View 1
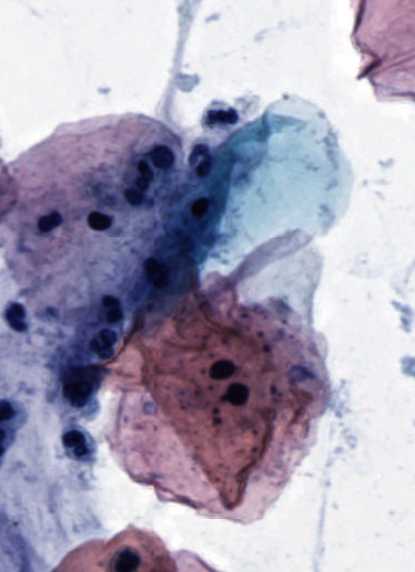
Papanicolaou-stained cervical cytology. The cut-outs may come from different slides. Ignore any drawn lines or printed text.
Seen here: superficial squamous cell(s) (category: normal cellular component).
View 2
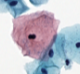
The finding here is superficial squamous cell(s).